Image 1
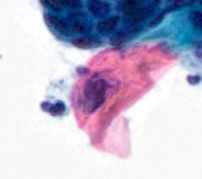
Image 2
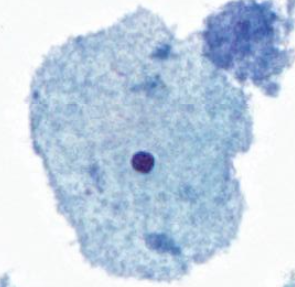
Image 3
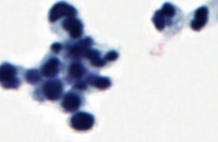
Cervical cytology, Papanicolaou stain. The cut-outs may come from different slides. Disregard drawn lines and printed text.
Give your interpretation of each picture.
Image 1: atypical squamous cells of undetermined significance (ASC-US)
Image 2: Gardnerella vaginalis (shift in flora suggestive of bacterial vaginosis)
Image 3: polymorphonuclear neutrophil(s)